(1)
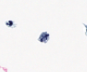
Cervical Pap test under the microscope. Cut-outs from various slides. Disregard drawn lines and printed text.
Finding: neutrophil(s)
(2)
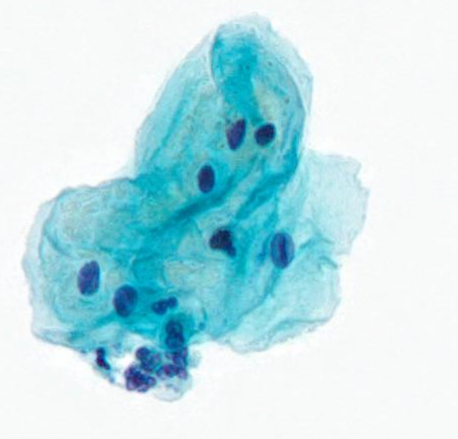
Finding: intermediate squamous cell(s)
Category: normal cellular component
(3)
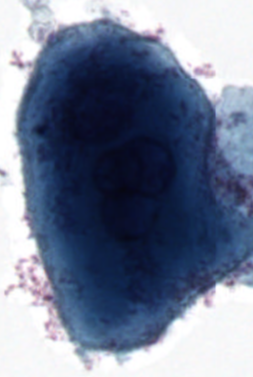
Finding: cellular changes consistent with herpes simplex virus
Category: organism
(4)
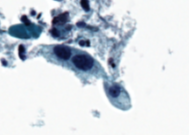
Finding: atypical endocervical cells, not otherwise specified
Category: epithelial cell abnormality, glandular